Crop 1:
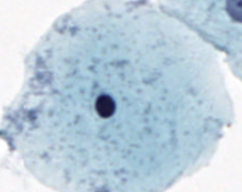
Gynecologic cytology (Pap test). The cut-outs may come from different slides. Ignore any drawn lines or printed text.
Superficial squamous cell(s).
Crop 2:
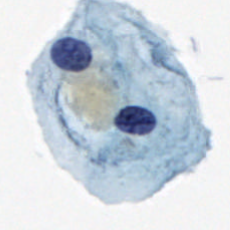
Seen here: intermediate squamous cell(s) (category: normal cellular component).
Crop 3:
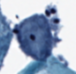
The finding here is Gardnerella vaginalis.